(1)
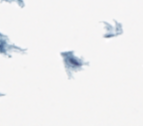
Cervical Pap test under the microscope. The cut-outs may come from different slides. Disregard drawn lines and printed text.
{"finding": "Trichomonas vaginalis", "category": "organism"}
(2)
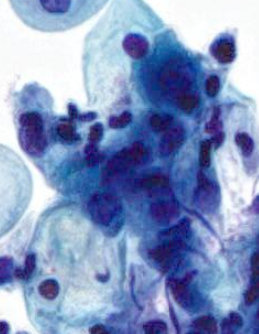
{"finding": "HSV-infected cell(s)", "category": "organism"}